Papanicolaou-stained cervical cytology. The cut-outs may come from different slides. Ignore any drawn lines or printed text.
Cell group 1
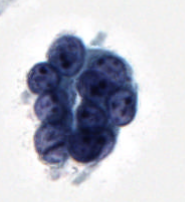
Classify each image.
Seen here: adenocarcinoma in situ (category: epithelial cell abnormality, glandular).
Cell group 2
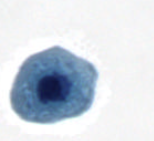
This shows parabasal cell(s).
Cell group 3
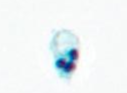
This shows neutrophil(s).
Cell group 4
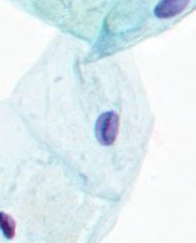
Interpretation: intermediate squamous cell(s).
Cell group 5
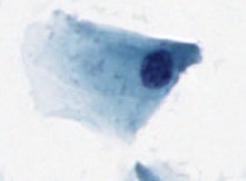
Intermediate squamous cell(s). Category: normal cellular component.
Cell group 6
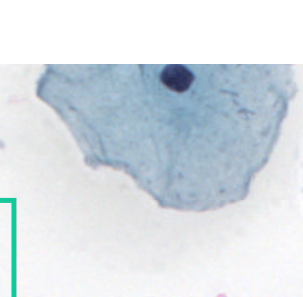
Intermediate squamous cell(s).